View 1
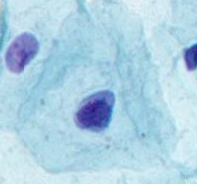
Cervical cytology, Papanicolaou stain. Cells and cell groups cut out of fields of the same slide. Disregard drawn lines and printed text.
Read as intermediate squamous cell(s).
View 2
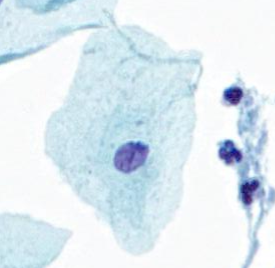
Intermediate squamous cell(s). Category: normal cellular component.